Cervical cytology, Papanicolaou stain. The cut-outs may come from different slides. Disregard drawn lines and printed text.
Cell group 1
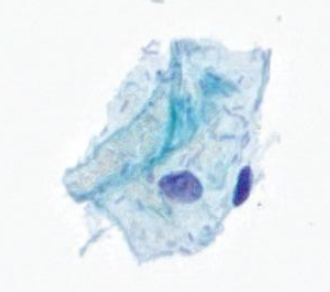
This shows intermediate squamous cell(s).
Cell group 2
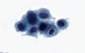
This shows high-grade squamous intraepithelial lesion (HSIL).
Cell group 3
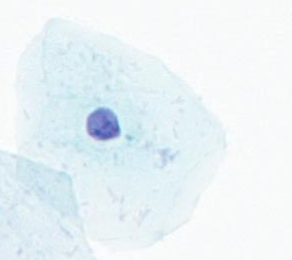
Read as ASC-US.
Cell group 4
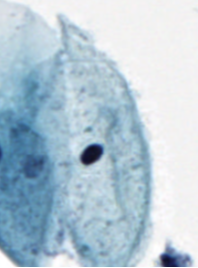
Superficial squamous cell(s). Category: normal cellular component.